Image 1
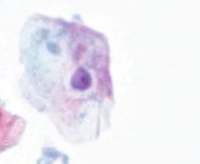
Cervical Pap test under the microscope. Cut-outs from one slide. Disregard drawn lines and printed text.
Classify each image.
Interpretation: squamous cell(s) with a perinuclear halo.
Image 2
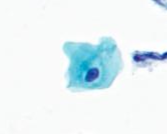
This shows squamous cell(s) with a perinuclear halo.
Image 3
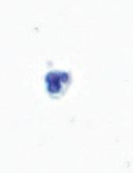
Read as neutrophil(s).